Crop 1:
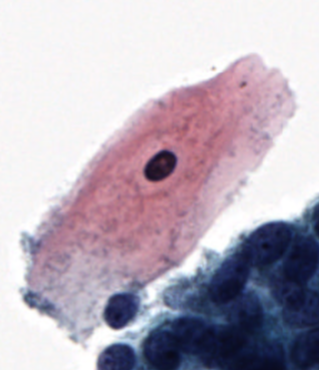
Gynecologic cytology (Pap test).
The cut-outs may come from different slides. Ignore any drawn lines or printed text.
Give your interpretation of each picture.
Superficial squamous cell(s). Category: normal cellular component.
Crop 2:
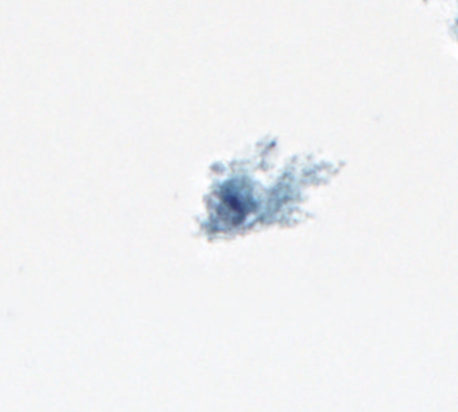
Trichomonas vaginalis.
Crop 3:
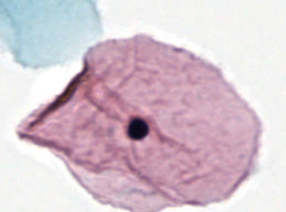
The finding here is superficial squamous cell(s).
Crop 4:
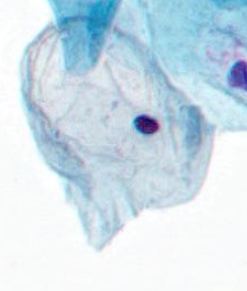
Read as superficial squamous cell(s).
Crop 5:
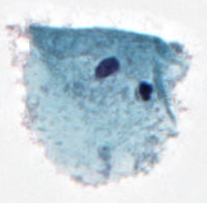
Superficial squamous cell(s). Category: normal cellular component.